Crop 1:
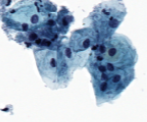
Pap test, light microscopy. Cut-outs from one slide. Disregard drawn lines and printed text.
Neutrophil(s).
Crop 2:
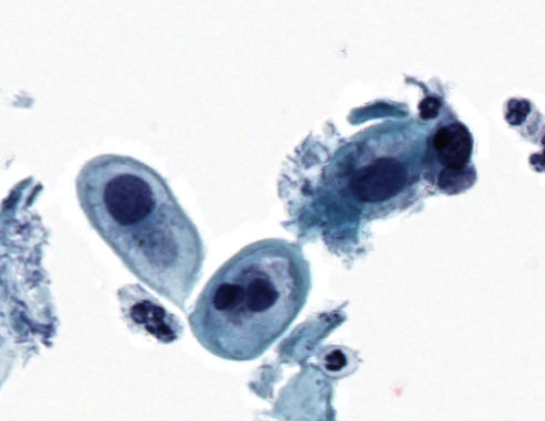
This shows ASC-US.
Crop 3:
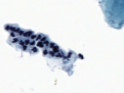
Read as neutrophil(s).
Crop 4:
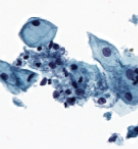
This shows neutrophil(s).